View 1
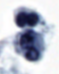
Gynecologic cytology (Pap test).
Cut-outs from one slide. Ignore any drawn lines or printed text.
Read as polymorphonuclear neutrophil(s).
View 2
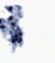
Interpretation: polymorphonuclear neutrophil(s).